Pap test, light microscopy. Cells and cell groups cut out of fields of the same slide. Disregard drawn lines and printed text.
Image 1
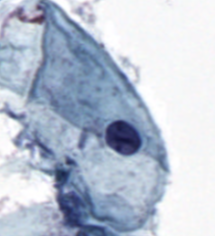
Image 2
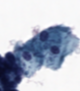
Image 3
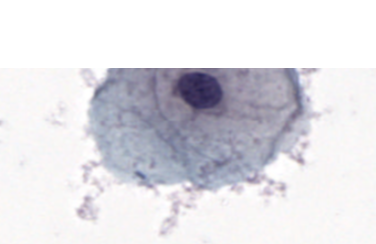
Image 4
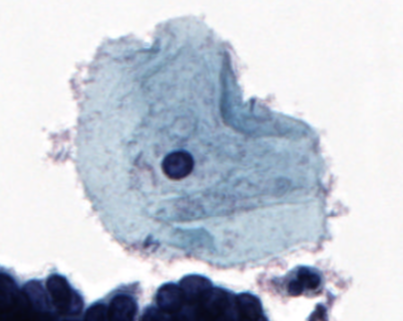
Image 1: intermediate squamous cell(s)
Image 2: intermediate squamous cell(s)
Image 3: intermediate squamous cell(s)
Image 4: intermediate squamous cell(s)